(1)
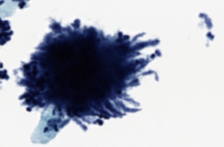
Cervical cytology, Papanicolaou stain.
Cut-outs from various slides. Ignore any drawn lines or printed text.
Seen here: bacteria morphologically consistent with Actinomyces spp. (category: organism).
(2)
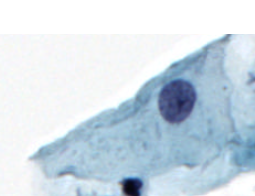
Intermediate squamous cell(s). Category: normal cellular component.
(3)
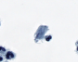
The finding here is Trichomonas vaginalis.
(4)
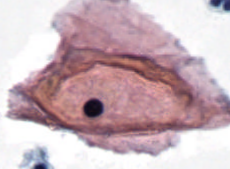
The finding here is superficial squamous cell(s).
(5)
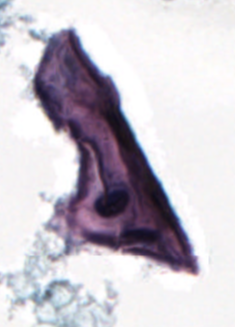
This shows superficial squamous cell(s).
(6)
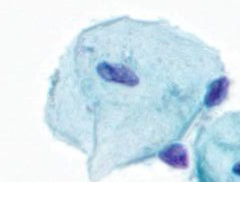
This shows intermediate squamous cell(s).